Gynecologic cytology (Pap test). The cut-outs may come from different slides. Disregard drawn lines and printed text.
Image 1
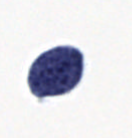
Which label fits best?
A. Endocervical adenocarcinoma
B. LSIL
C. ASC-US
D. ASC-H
D. ASC-H
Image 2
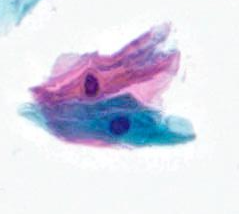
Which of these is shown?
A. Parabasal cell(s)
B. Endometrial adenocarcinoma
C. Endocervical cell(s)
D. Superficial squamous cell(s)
D. Superficial squamous cell(s)